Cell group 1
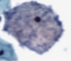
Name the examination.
Pap test, light microscopy.
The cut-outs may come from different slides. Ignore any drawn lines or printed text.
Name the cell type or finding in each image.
Seen here: Gardnerella vaginalis (shift in flora suggestive of bacterial vaginosis) (category: organism).
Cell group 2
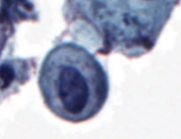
Low-grade squamous intraepithelial lesion (LSIL).
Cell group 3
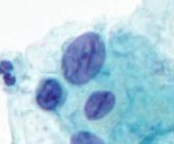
Atypical squamous cells of undetermined significance (ASC-US).
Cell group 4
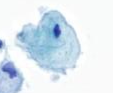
Read as intermediate squamous cell(s).
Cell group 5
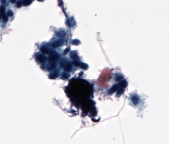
High-grade squamous intraepithelial lesion (HSIL). Category: epithelial cell abnormality, squamous.
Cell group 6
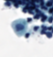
Parabasal cell(s). Category: normal cellular component.
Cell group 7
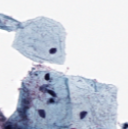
The finding here is intermediate squamous cell(s).
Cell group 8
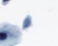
Read as Trichomonas vaginalis.